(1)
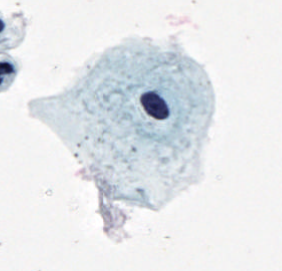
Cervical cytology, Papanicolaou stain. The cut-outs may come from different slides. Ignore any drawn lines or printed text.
Interpretation: intermediate squamous cell(s).
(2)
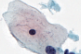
The finding here is superficial squamous cell(s).
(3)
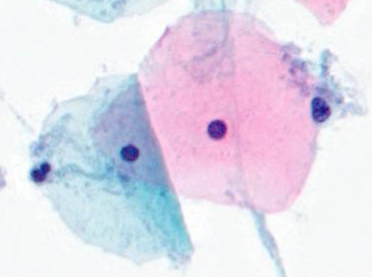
Interpretation: superficial squamous cell(s).
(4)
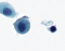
Seen here: basal cell(s) (category: normal cellular component).
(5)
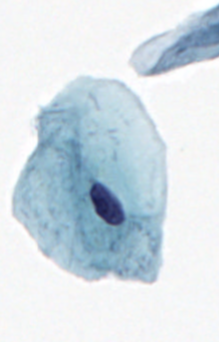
Seen here: intermediate squamous cell(s) (category: normal cellular component).